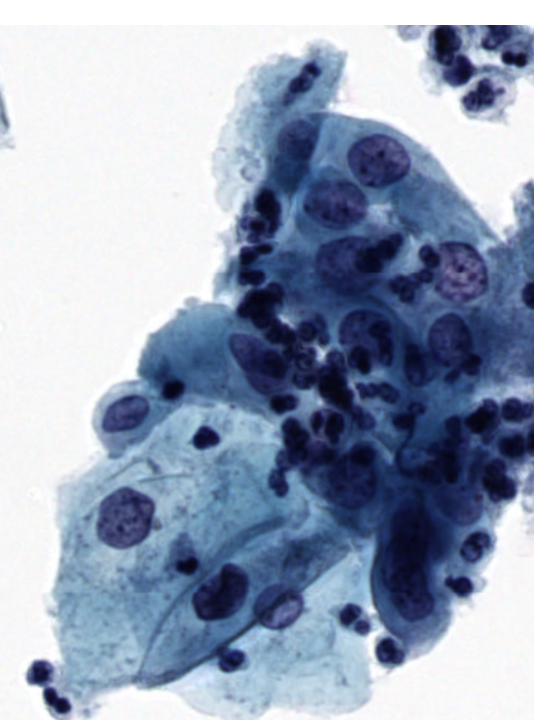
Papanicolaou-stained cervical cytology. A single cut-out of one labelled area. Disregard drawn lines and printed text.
Finding: low-grade squamous intraepithelial lesion (LSIL)
Category: epithelial cell abnormality, squamous